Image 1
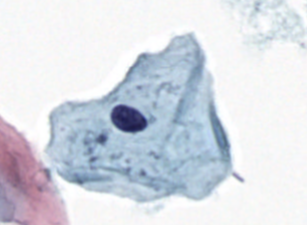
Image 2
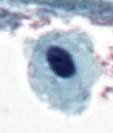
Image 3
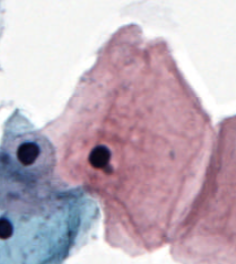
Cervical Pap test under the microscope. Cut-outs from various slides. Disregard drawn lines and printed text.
Image 1: intermediate squamous cell(s)
Image 2: squamous metaplasia
Image 3: superficial squamous cell(s)